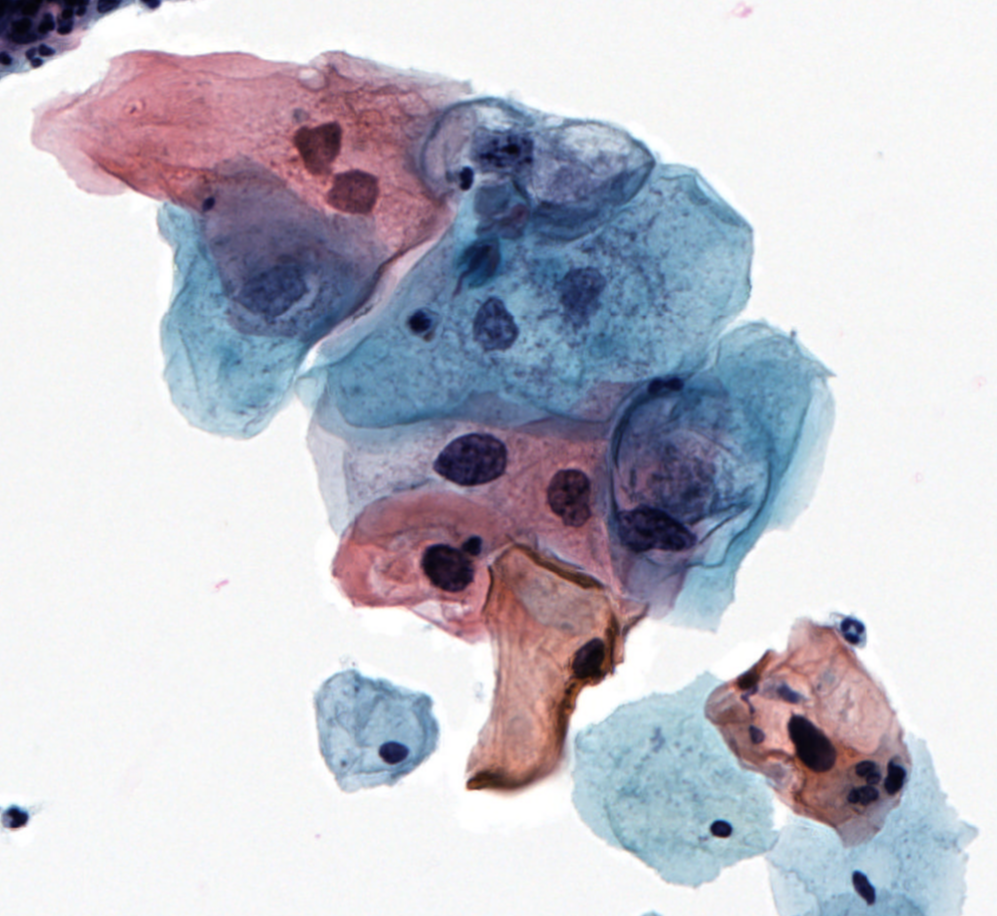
Gynecologic cytology (Pap test).
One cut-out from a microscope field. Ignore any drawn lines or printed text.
Finding: LSIL
Category: epithelial cell abnormality, squamous